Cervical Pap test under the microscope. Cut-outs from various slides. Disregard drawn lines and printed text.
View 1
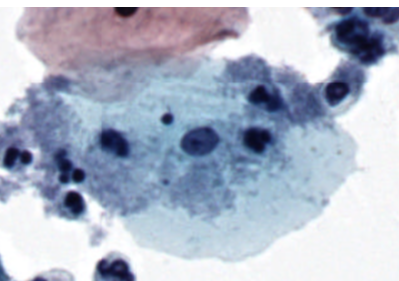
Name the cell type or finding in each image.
Intermediate squamous cell(s). Category: normal cellular component.
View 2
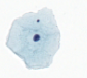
Superficial squamous cell(s).
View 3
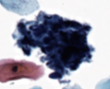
Seen here: endocervical cell(s) (category: normal cellular component).
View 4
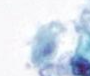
Interpretation: Trichomonas vaginalis.
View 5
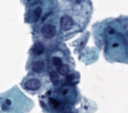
The finding here is LSIL.